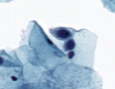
Gynecologic cytology (Pap test).
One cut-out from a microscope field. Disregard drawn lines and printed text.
Interpretation: atypical squamous cells, cannot exclude HSIL (ASC-H).